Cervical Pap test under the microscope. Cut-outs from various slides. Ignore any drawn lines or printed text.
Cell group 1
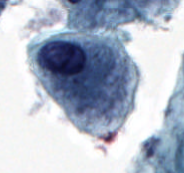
This shows LSIL.
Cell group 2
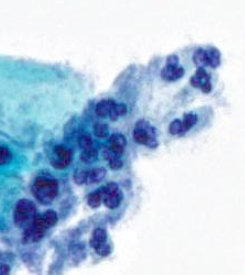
Polymorphonuclear neutrophil(s).
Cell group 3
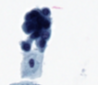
Read as squamous metaplasia.
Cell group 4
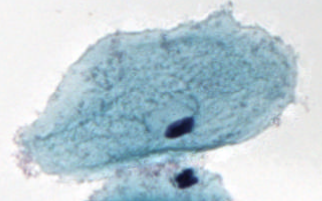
Superficial squamous cell(s).